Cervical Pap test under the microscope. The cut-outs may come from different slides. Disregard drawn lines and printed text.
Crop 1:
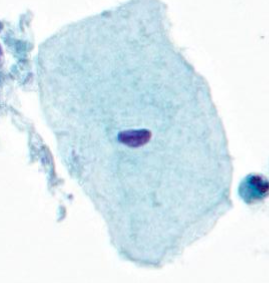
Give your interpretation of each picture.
This shows superficial squamous cell(s).
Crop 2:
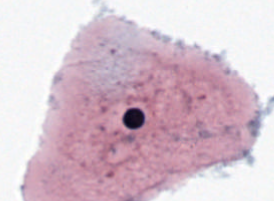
This shows superficial squamous cell(s).
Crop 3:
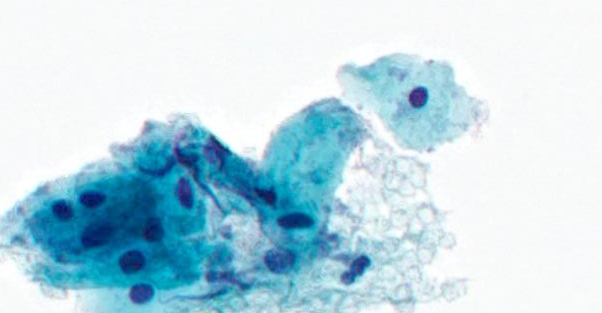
Seen here: intermediate squamous cell(s) (category: normal cellular component).
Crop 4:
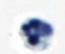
The finding here is neutrophil(s).
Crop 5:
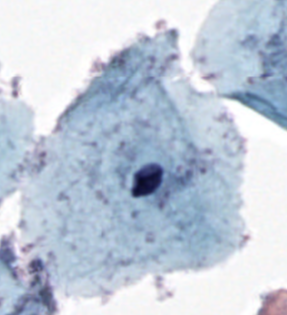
Seen here: shift in flora suggestive of bacterial vaginosis (category: organism).
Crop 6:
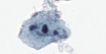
Seen here: intermediate squamous cell(s) (category: normal cellular component).
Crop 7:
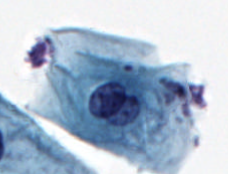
This shows intermediate squamous cell(s).
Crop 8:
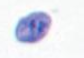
Lymphocyte(s).